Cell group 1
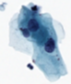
Gynecologic cytology (Pap test).
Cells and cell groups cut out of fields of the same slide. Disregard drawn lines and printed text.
{"finding": "ASC-US", "category": "epithelial cell abnormality, squamous"}
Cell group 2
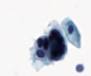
{"finding": "ASC-H", "category": "epithelial cell abnormality, squamous"}
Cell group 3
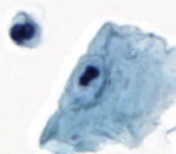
{"finding": "superficial squamous cell(s)", "category": "normal cellular component"}
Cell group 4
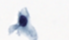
{"finding": "ASC-H", "category": "epithelial cell abnormality, squamous"}
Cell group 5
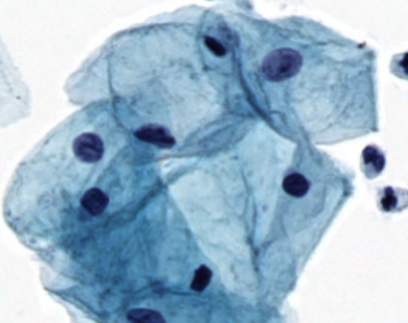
{"finding": "intermediate squamous cell(s)", "category": "normal cellular component"}
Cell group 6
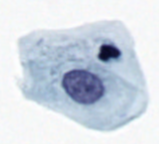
{"finding": "intermediate squamous cell(s)", "category": "normal cellular component"}